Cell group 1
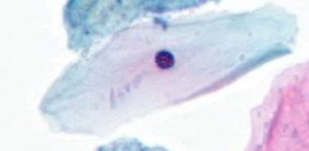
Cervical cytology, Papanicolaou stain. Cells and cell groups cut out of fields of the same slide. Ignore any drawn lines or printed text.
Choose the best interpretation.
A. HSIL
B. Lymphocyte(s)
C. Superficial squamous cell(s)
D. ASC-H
C. Superficial squamous cell(s)
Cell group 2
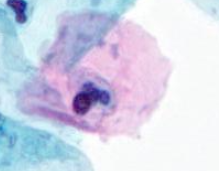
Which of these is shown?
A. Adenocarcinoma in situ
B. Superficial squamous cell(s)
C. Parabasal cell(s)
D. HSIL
B. Superficial squamous cell(s)